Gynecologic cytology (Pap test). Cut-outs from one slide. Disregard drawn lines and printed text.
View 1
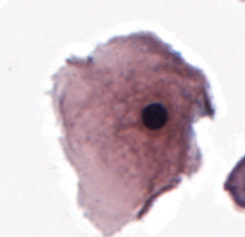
Superficial squamous cell(s). Category: normal cellular component.
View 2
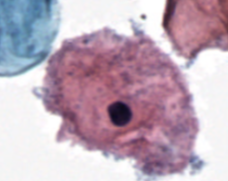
Superficial squamous cell(s). Category: normal cellular component.
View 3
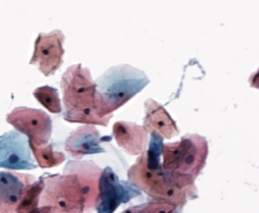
Fungal organisms morphologically consistent with Candida spp. Category: organism.
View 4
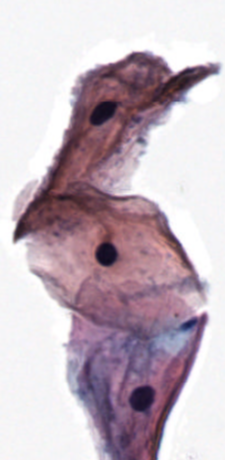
Interpretation: superficial squamous cell(s).
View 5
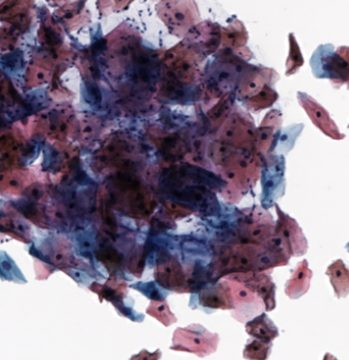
Read as fungal organisms morphologically consistent with Candida spp.